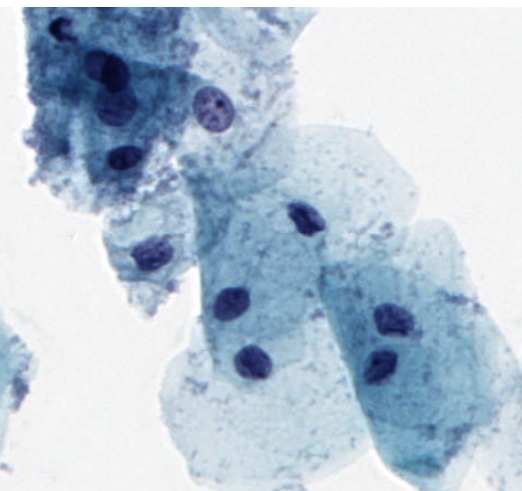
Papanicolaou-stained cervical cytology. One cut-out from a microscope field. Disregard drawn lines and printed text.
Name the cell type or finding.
Intermediate squamous cell(s).